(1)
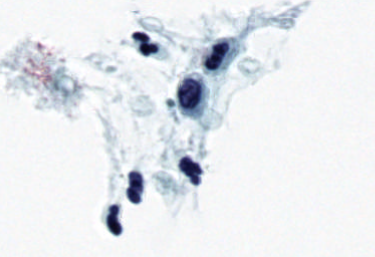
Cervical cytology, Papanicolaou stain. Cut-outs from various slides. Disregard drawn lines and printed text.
Interpretation: polymorphonuclear neutrophil(s).
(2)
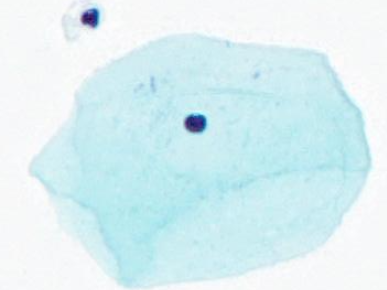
Read as superficial squamous cell(s).
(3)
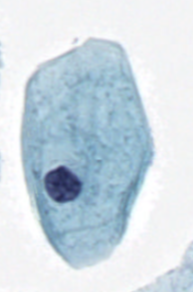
The finding here is intermediate squamous cell(s).
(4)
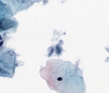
Read as Trichomonas vaginalis.
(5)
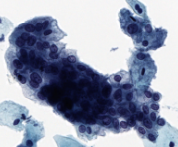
Read as HSIL.
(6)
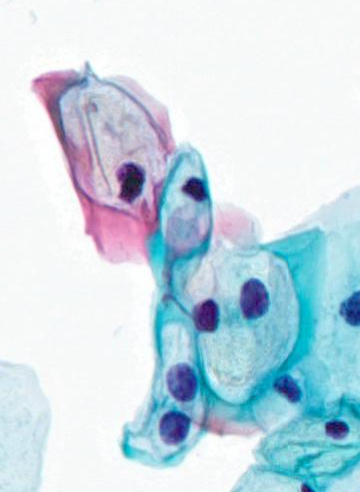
This shows LSIL.
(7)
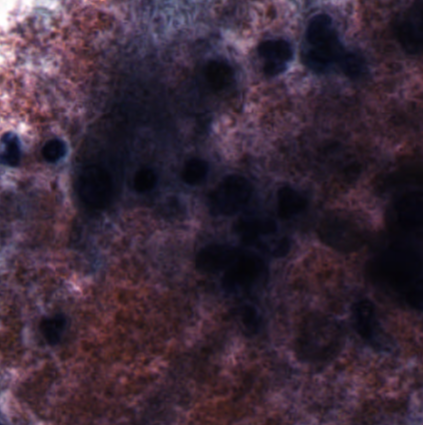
This shows squamous cell carcinoma.
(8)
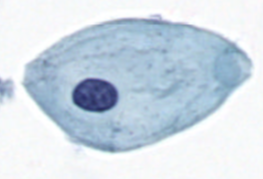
Seen here: intermediate squamous cell(s) (category: normal cellular component).